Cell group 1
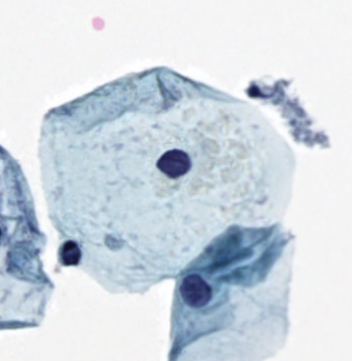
Gynecologic cytology (Pap test).
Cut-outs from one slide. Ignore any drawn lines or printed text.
Intermediate squamous cell(s).
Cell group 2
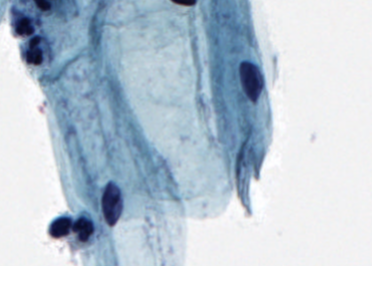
Intermediate squamous cell(s). Category: normal cellular component.
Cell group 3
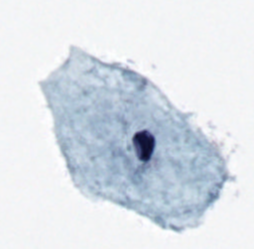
Intermediate squamous cell(s).
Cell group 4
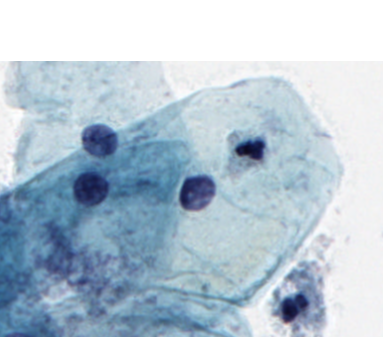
Intermediate squamous cell(s).
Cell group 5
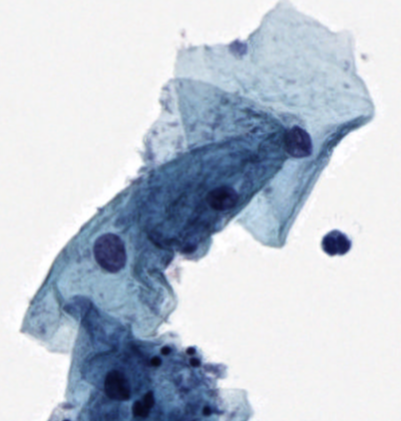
Read as intermediate squamous cell(s).